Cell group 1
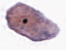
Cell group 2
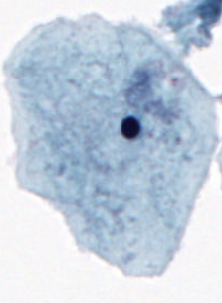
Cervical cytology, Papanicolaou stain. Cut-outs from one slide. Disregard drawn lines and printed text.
Cell group 1: superficial squamous cell(s)
Cell group 2: superficial squamous cell(s)